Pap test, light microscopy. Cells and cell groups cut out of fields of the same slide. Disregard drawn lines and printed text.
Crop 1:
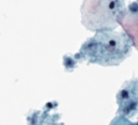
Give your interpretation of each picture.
Trichomonas vaginalis.
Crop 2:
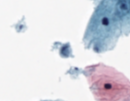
Trichomonas vaginalis. Category: organism.
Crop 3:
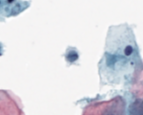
Interpretation: Trichomonas vaginalis.
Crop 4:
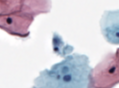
Trichomonas vaginalis.
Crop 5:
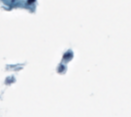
This shows Trichomonas vaginalis.
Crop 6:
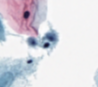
Read as Trichomonas vaginalis.
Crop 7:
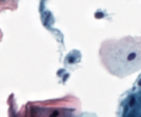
Read as Trichomonas vaginalis.
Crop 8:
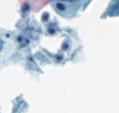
The finding here is Trichomonas vaginalis.